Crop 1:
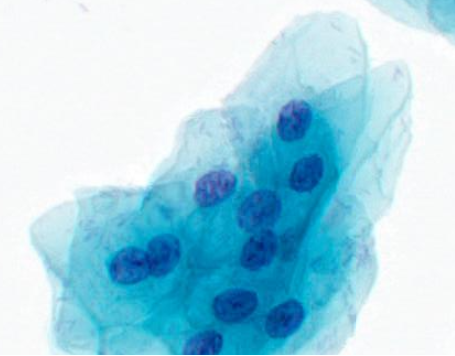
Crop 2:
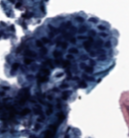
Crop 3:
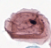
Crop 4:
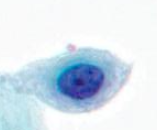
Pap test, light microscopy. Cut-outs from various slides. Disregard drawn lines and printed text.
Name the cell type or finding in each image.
Crop 1: intermediate squamous cell(s)
Crop 2: endocervical glandular cell(s)
Crop 3: superficial squamous cell(s)
Crop 4: atypical squamous cells, cannot exclude HSIL (ASC-H)